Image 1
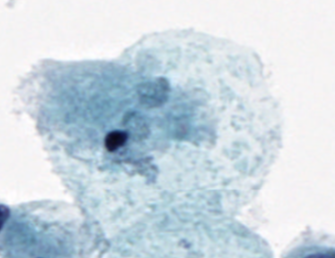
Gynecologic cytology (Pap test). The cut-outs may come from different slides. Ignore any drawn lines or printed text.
Superficial squamous cell(s). Category: normal cellular component.
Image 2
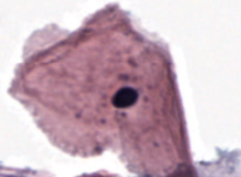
This shows superficial squamous cell(s).
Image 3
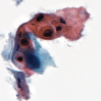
Interpretation: keratotic change.
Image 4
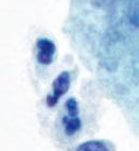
This shows neutrophil(s).
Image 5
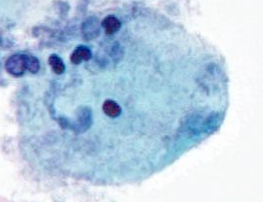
Read as superficial squamous cell(s).
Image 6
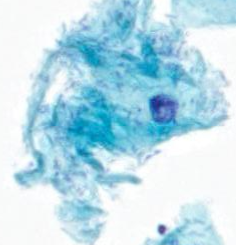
Superficial squamous cell(s).
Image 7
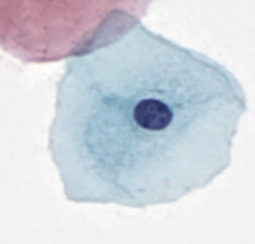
This shows intermediate squamous cell(s).
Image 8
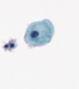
Interpretation: parabasal cell(s).